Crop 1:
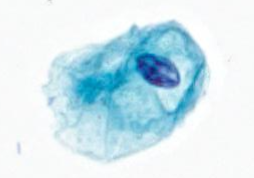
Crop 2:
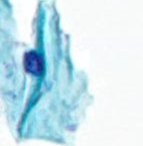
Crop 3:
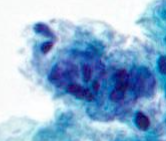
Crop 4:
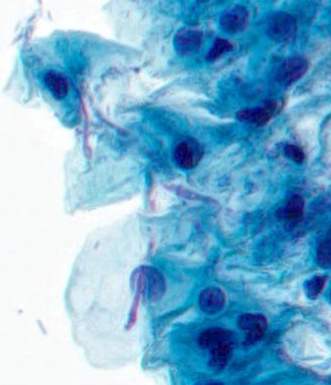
Cervical Pap test under the microscope.
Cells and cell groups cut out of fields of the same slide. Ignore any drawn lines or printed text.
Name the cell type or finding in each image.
Crop 1: atypical squamous cells of undetermined significance (ASC-US)
Crop 2: superficial squamous cell(s)
Crop 3: Gardnerella vaginalis
Crop 4: fungal organisms morphologically consistent with Candida spp.